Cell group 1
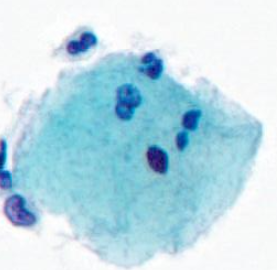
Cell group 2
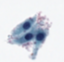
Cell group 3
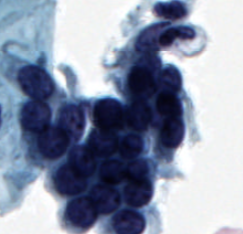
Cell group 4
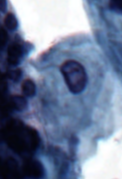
Gynecologic cytology (Pap test).
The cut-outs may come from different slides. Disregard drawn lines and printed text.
Cell group 1: superficial squamous cell(s)
Cell group 2: endocervical cell(s)
Cell group 3: endocervical cell(s)
Cell group 4: intermediate squamous cell(s)